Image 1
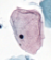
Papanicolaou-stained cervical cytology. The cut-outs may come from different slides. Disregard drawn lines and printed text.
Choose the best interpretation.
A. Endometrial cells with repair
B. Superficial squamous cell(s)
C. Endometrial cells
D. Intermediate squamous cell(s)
B. Superficial squamous cell(s)
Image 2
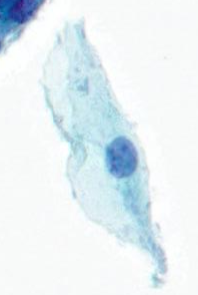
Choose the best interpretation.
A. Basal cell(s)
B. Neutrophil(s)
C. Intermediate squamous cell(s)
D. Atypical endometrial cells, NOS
C. Intermediate squamous cell(s)
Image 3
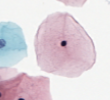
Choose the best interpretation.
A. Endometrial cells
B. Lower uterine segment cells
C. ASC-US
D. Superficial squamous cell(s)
D. Superficial squamous cell(s)